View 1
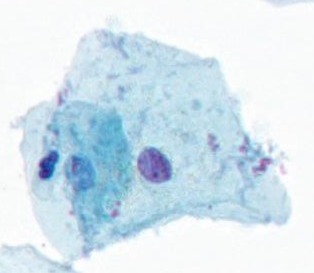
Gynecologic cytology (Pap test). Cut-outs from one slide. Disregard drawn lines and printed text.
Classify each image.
Intermediate squamous cell(s).
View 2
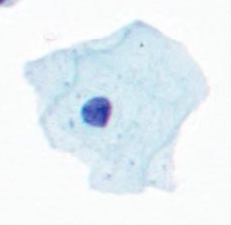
Interpretation: superficial squamous cell(s).
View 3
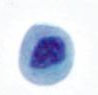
The finding here is ASC-H.
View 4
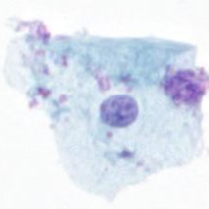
Seen here: intermediate squamous cell(s) (category: normal cellular component).
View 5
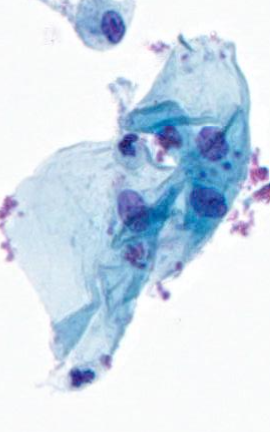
Interpretation: intermediate squamous cell(s).
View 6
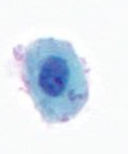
The finding here is parabasal cell(s).